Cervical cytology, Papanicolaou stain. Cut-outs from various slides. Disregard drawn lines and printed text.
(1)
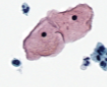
Finding: superficial squamous cell(s)
Category: normal cellular component
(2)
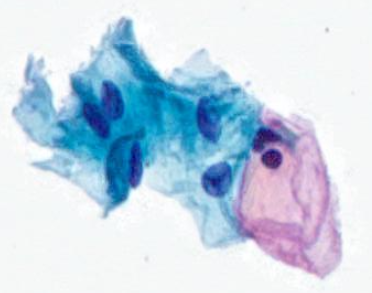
Finding: intermediate squamous cell(s)
Category: normal cellular component
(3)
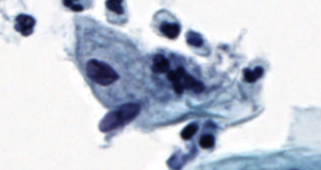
Finding: intermediate squamous cell(s)
Category: normal cellular component
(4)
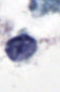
Finding: histiocyte(s)
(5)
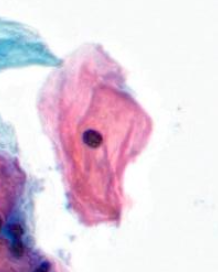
Finding: superficial squamous cell(s)
Category: normal cellular component
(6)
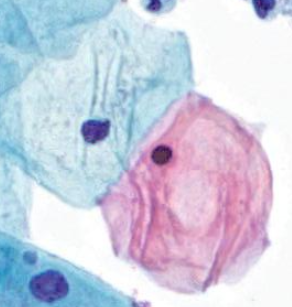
Finding: superficial squamous cell(s)
Category: normal cellular component
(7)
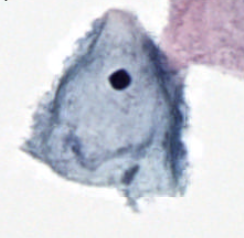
Finding: superficial squamous cell(s)
Category: normal cellular component
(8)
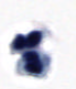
Finding: neutrophil(s)